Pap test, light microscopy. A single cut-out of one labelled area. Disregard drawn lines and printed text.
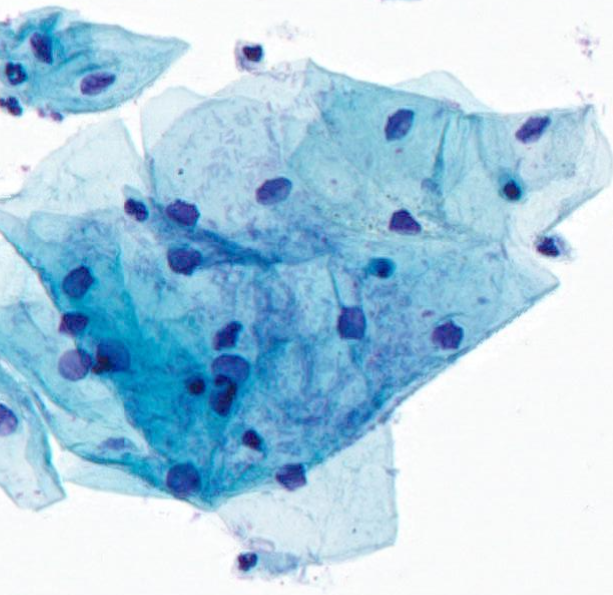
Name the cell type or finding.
Read as intermediate squamous cell(s).